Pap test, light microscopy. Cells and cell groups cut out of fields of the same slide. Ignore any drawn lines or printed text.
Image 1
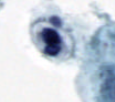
Finding: polymorphonuclear neutrophil(s)
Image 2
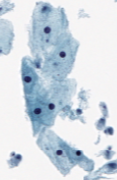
Finding: shift in flora suggestive of bacterial vaginosis
Category: organism
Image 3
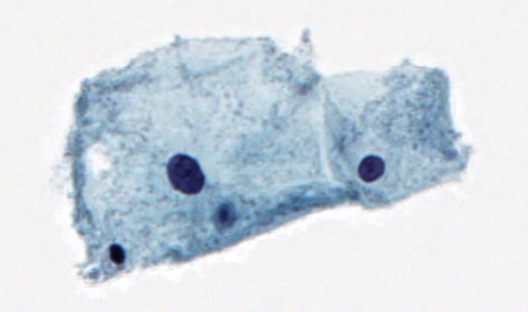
Finding: shift in flora suggestive of bacterial vaginosis
Category: organism
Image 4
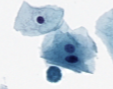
Finding: shift in flora suggestive of bacterial vaginosis
Category: organism
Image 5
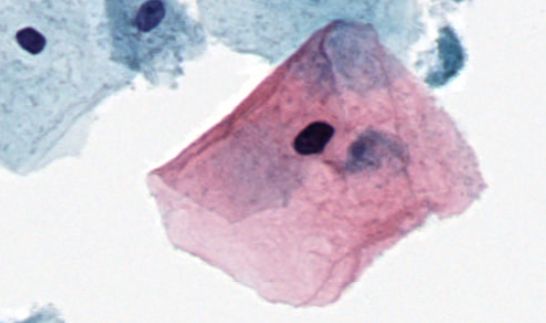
Finding: superficial squamous cell(s)
Category: normal cellular component
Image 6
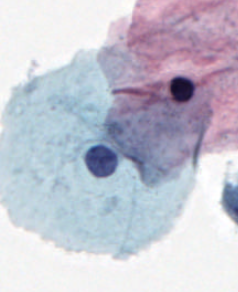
Finding: intermediate squamous cell(s)
Category: normal cellular component